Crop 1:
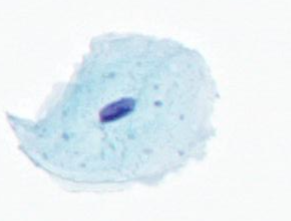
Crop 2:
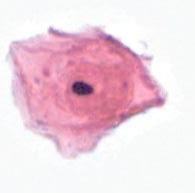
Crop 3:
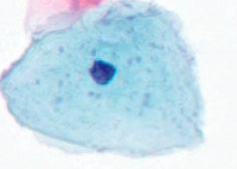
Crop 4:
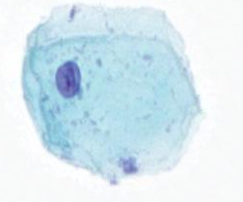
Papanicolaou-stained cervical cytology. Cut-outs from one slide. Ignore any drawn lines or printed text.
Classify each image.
Crop 1: intermediate squamous cell(s)
Crop 2: superficial squamous cell(s)
Crop 3: intermediate squamous cell(s)
Crop 4: intermediate squamous cell(s)